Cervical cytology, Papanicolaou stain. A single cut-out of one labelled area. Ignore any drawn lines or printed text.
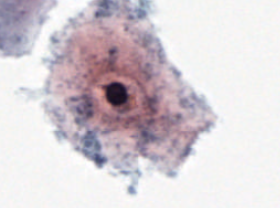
Finding: Gardnerella vaginalis
Category: organism